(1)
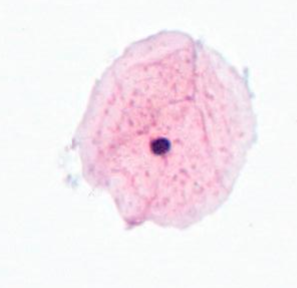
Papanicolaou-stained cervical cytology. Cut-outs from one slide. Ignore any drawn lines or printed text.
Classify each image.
This shows superficial squamous cell(s).
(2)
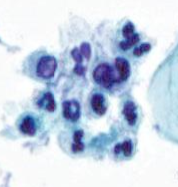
Interpretation: neutrophil(s).
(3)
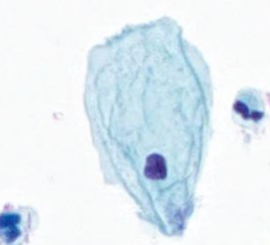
This shows intermediate squamous cell(s).
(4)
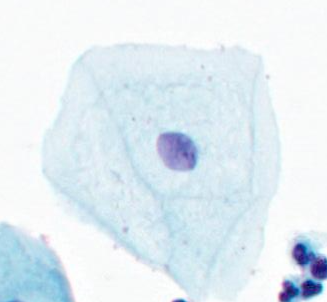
Read as intermediate squamous cell(s).
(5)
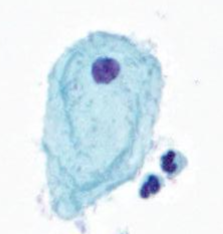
This shows intermediate squamous cell(s).